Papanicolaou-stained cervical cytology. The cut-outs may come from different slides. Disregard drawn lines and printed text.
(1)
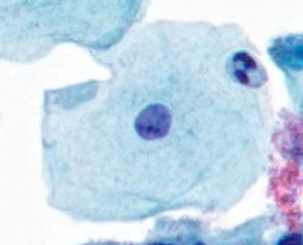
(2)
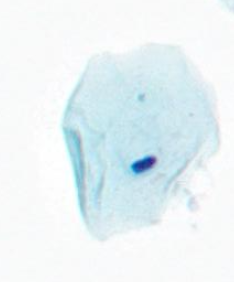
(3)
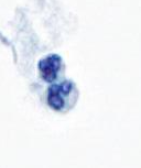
Image 1: intermediate squamous cell(s)
Image 2: superficial squamous cell(s)
Image 3: polymorphonuclear neutrophil(s)